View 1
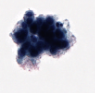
Pap test, light microscopy.
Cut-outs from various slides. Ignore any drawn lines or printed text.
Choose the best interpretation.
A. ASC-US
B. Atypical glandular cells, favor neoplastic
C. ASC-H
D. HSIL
C. ASC-H
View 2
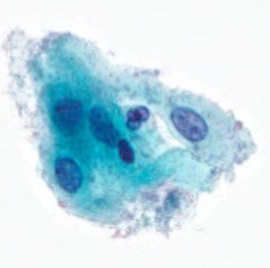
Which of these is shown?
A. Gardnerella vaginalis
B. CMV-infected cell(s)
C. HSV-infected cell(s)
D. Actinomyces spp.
A. Gardnerella vaginalis